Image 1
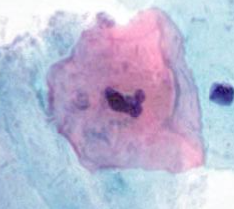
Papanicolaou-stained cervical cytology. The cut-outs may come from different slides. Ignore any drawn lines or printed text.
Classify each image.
The finding here is superficial squamous cell(s).
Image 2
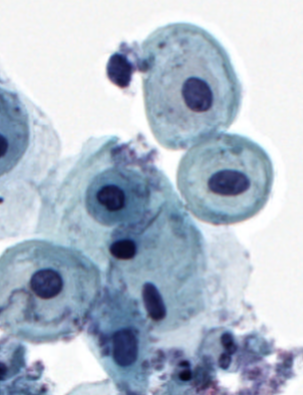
Read as parabasal cell(s).
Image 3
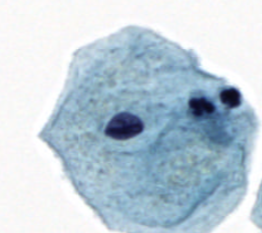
This shows intermediate squamous cell(s).
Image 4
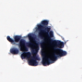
Seen here: atypical glandular cells, NOS (category: epithelial cell abnormality, glandular).